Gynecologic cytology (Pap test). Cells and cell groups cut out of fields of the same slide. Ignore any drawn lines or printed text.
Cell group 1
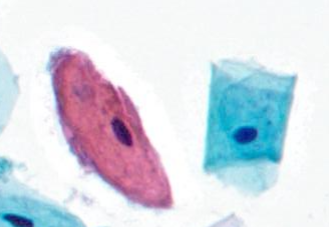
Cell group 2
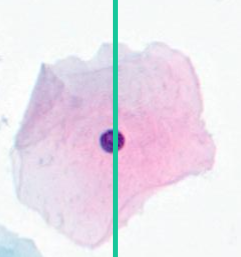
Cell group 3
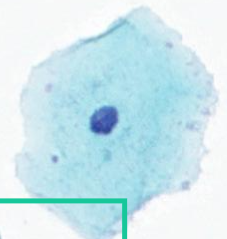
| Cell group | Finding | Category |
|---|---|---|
| 1 | superficial squamous cell(s) | normal cellular component |
| 2 | superficial squamous cell(s) | normal cellular component |
| 3 | intermediate squamous cell(s) | normal cellular component |